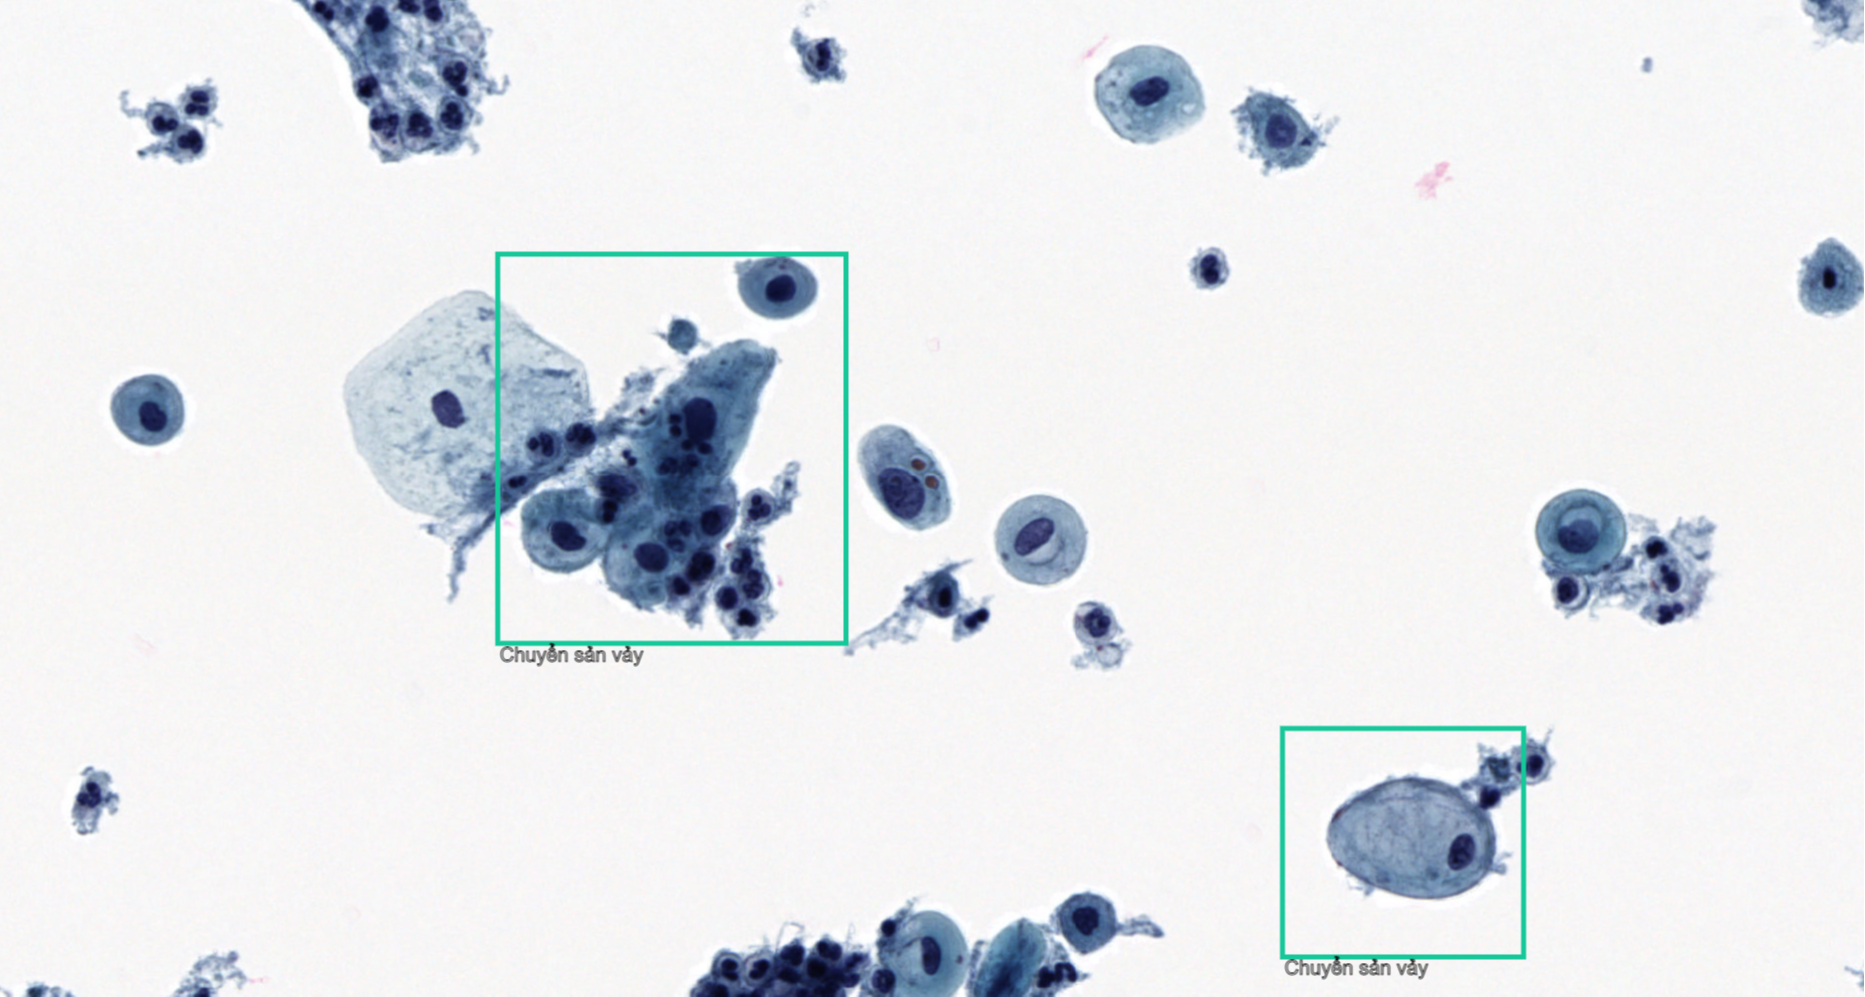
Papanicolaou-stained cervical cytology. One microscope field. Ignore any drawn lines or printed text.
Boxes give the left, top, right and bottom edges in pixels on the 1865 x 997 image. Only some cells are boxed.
- left=77, top=333, right=226, bottom=477: squamous metaplasia
- left=498, top=255, right=846, bottom=644: squamous metaplasia
- left=973, top=483, right=1113, bottom=614: squamous metaplasia
- left=1493, top=452, right=1685, bottom=601: squamous metaplasia